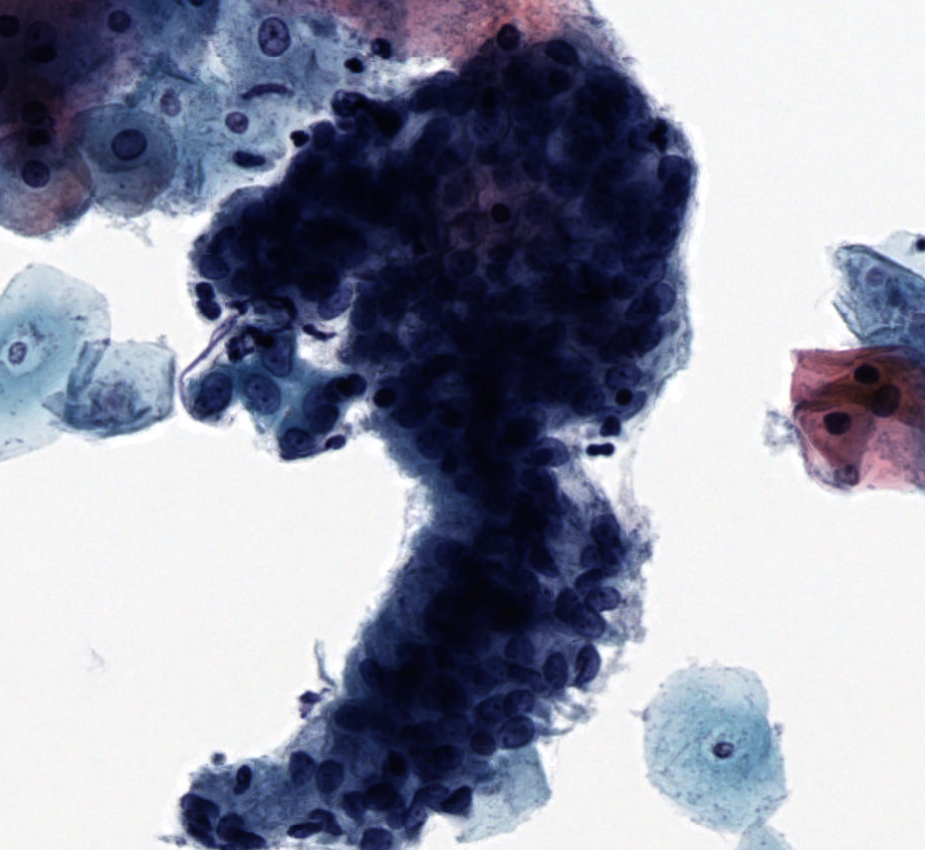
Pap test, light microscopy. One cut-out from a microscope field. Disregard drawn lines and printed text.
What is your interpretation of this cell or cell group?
Read as endocervical glandular cell(s).